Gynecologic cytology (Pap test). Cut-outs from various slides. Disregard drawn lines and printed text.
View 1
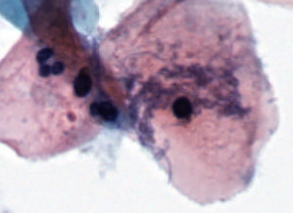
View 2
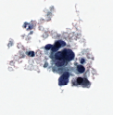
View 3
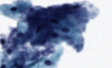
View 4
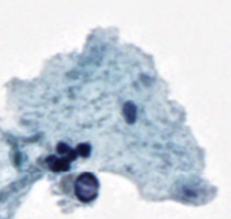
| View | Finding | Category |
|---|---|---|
| 1 | superficial squamous cell(s) | normal cellular component |
| 2 | high-grade squamous intraepithelial lesion (HSIL) | epithelial cell abnormality, squamous |
| 3 | Gardnerella vaginalis (shift in flora suggestive of bacterial vaginosis) | organism |
| 4 | superficial squamous cell(s) | normal cellular component |